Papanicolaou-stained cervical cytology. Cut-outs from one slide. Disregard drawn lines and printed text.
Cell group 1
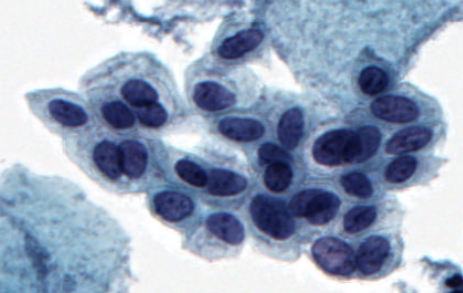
Finding: high-grade squamous intraepithelial lesion (HSIL)
Category: epithelial cell abnormality, squamous
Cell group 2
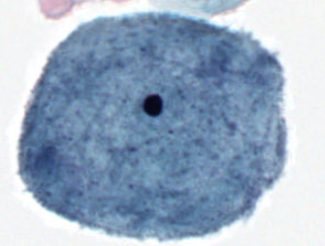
Finding: superficial squamous cell(s)
Category: normal cellular component
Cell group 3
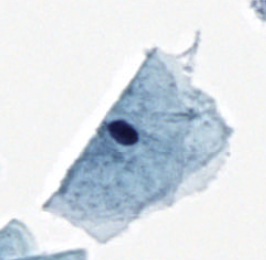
Finding: intermediate squamous cell(s)
Category: normal cellular component
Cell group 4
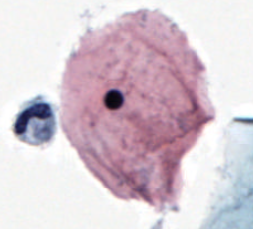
Finding: superficial squamous cell(s)
Category: normal cellular component
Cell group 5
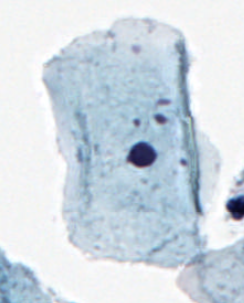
Finding: superficial squamous cell(s)
Category: normal cellular component
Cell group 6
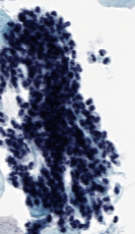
Finding: neutrophil(s)
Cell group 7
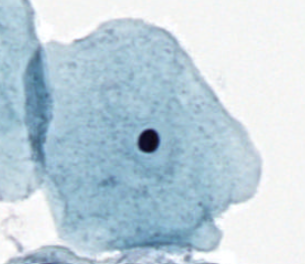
Finding: superficial squamous cell(s)
Category: normal cellular component
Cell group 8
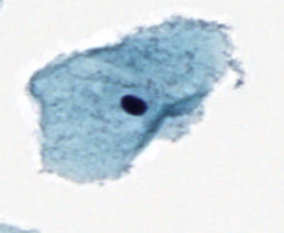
Finding: superficial squamous cell(s)
Category: normal cellular component